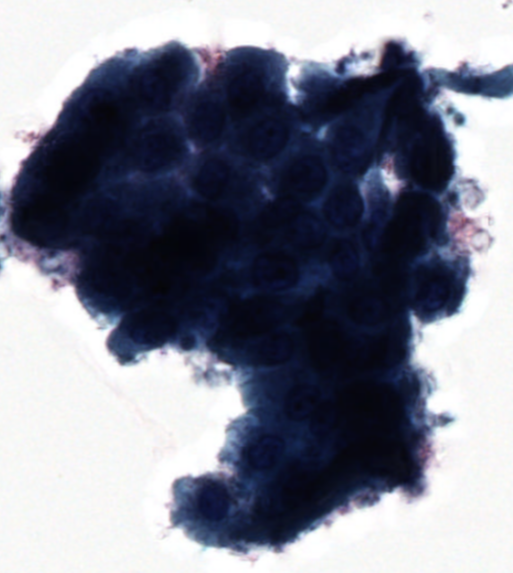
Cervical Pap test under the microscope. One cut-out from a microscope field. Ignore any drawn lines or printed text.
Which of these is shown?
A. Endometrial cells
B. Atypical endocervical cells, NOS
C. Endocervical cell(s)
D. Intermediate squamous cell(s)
C. Endocervical cell(s)